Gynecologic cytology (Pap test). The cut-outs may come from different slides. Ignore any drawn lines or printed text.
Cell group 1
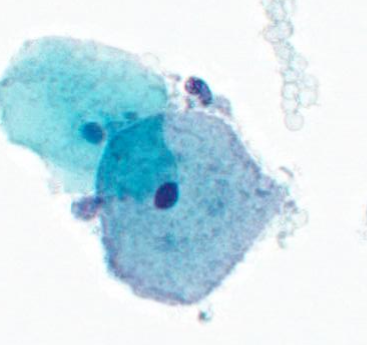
{"finding": "Gardnerella vaginalis", "category": "organism"}
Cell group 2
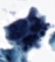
{"finding": "endocervical cell(s)", "category": "normal cellular component"}
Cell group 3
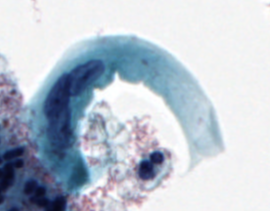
{"finding": "squamous metaplasia", "category": "non-neoplastic finding"}